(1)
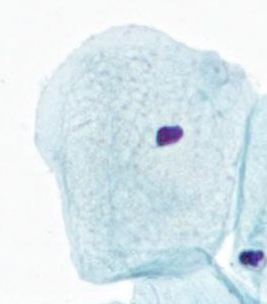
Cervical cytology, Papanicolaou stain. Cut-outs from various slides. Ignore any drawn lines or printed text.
Finding: superficial squamous cell(s)
Category: normal cellular component
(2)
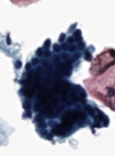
Finding: endocervical cell(s)
Category: normal cellular component
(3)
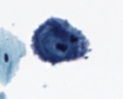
Finding: shift in flora suggestive of bacterial vaginosis
Category: organism
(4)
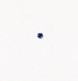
Finding: neutrophil(s)
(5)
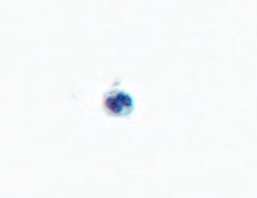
Finding: neutrophil(s)
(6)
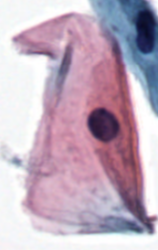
Finding: superficial squamous cell(s)
Category: normal cellular component
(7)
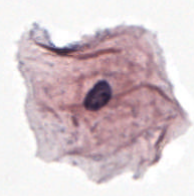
Finding: superficial squamous cell(s)
Category: normal cellular component
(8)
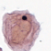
Finding: superficial squamous cell(s)
Category: normal cellular component